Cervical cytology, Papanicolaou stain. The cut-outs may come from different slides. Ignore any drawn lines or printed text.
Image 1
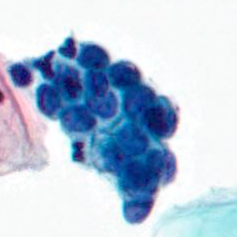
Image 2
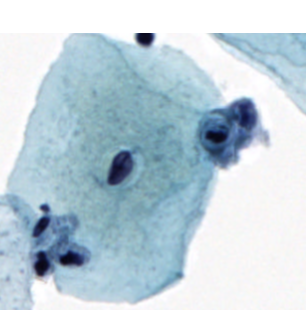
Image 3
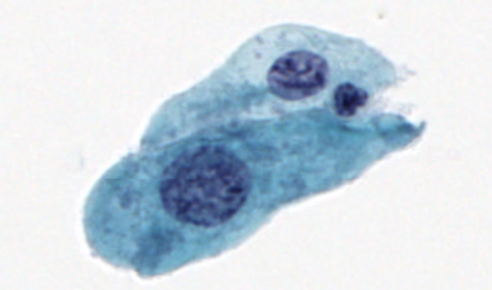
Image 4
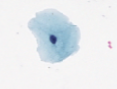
Image 1: endocervical glandular cell(s)
Image 2: intermediate squamous cell(s)
Image 3: squamous metaplasia
Image 4: intermediate squamous cell(s)